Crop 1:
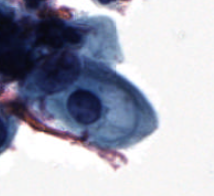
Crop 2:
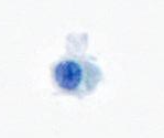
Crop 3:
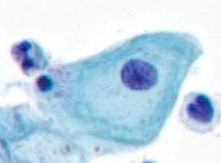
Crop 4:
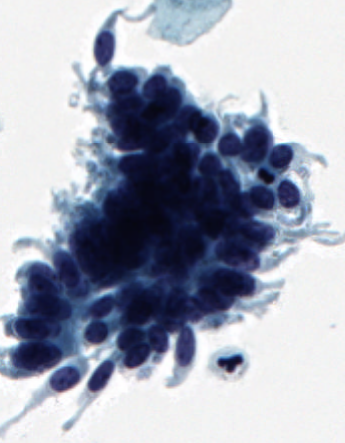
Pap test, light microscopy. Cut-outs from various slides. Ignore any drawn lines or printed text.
Crop 1: LSIL
Crop 2: histiocyte(s)
Crop 3: intermediate squamous cell(s)
Crop 4: endocervical glandular cell(s)